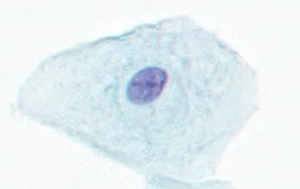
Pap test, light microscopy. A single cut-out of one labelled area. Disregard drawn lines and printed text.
Interpretation: intermediate squamous cell(s).